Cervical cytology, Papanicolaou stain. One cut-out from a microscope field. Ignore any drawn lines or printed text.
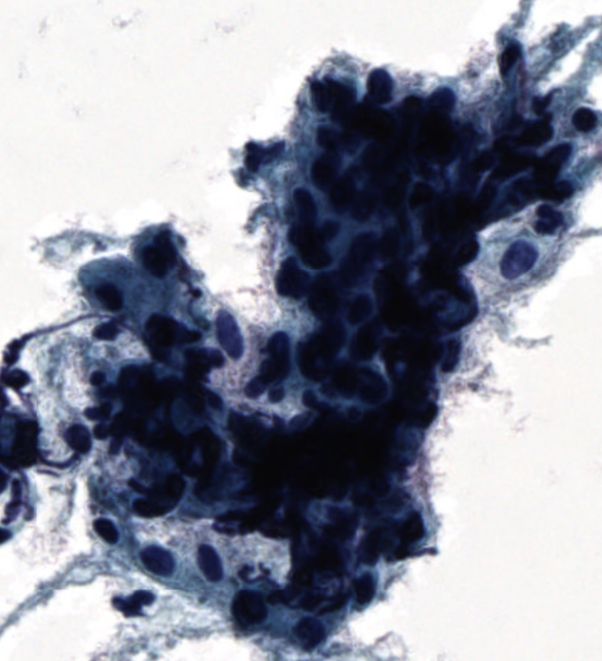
Finding: HSIL
Category: epithelial cell abnormality, squamous